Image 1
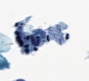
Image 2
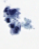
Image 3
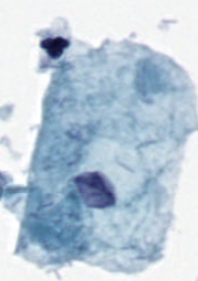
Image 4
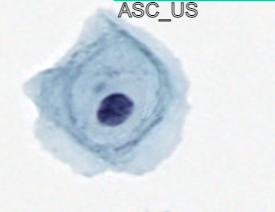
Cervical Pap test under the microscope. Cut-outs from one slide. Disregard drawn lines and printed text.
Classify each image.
Image 1: neutrophil(s)
Image 2: neutrophil(s)
Image 3: intermediate squamous cell(s)
Image 4: atypical squamous cells of undetermined significance (ASC-US)